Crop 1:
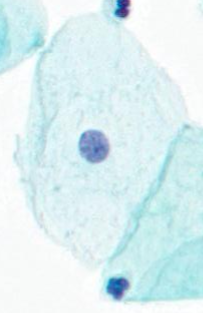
Papanicolaou-stained cervical cytology.
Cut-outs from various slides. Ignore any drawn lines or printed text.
The finding here is intermediate squamous cell(s).
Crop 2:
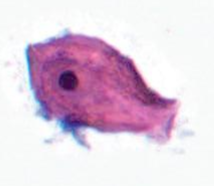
Read as shift in flora suggestive of bacterial vaginosis.
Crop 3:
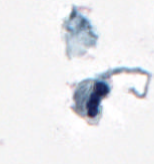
Read as polymorphonuclear neutrophil(s).
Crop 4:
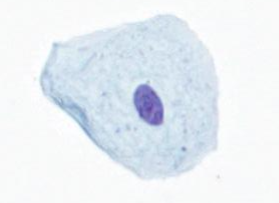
Intermediate squamous cell(s). Category: normal cellular component.